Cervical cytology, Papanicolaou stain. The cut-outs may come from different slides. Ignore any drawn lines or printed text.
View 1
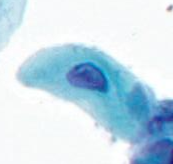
Squamous metaplasia.
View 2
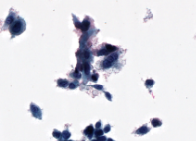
ASC-H.
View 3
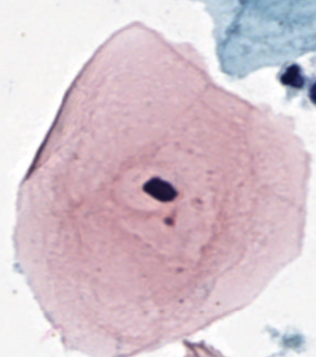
Interpretation: superficial squamous cell(s).
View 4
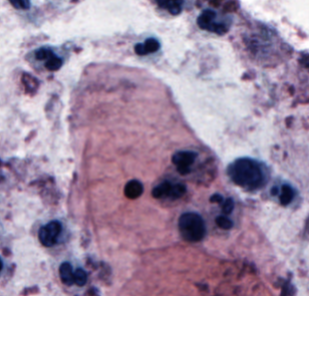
Read as superficial squamous cell(s).
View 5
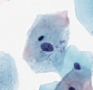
Interpretation: intermediate squamous cell(s).
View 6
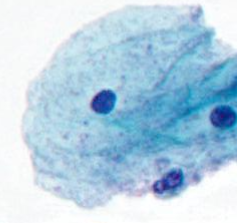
This shows intermediate squamous cell(s).